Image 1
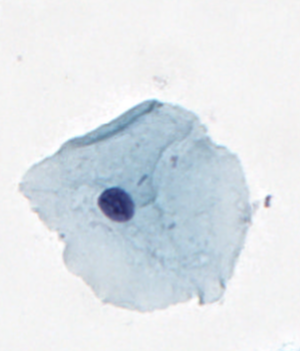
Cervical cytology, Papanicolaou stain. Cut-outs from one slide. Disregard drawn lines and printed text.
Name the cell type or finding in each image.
Intermediate squamous cell(s). Category: normal cellular component.
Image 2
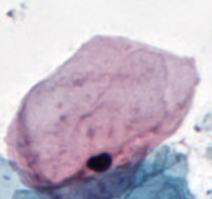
Read as superficial squamous cell(s).
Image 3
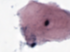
Read as superficial squamous cell(s).